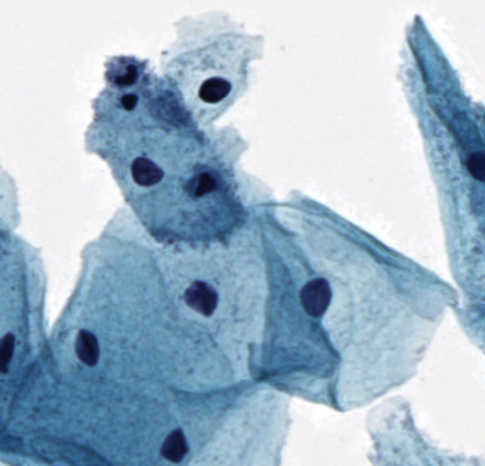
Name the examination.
Cervical Pap test under the microscope.
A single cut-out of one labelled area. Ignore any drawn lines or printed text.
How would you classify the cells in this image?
Read as intermediate squamous cell(s).